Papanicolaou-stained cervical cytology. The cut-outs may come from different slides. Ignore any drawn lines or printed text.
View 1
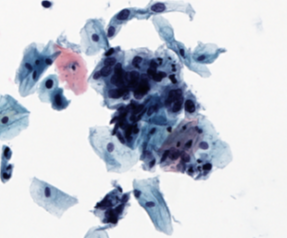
Read as HSIL.
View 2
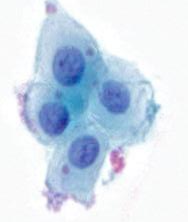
Interpretation: squamous metaplasia.
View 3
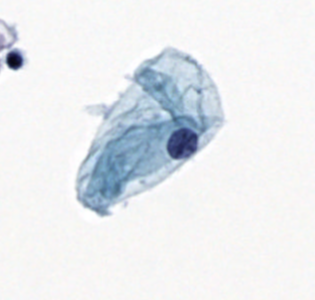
This shows intermediate squamous cell(s).
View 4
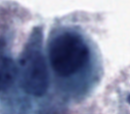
Parabasal cell(s). Category: normal cellular component.
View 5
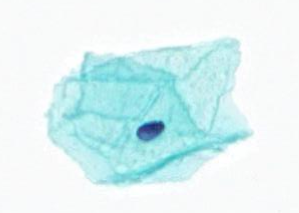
The finding here is superficial squamous cell(s).
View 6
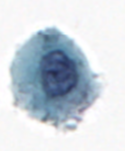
The finding here is parabasal cell(s).
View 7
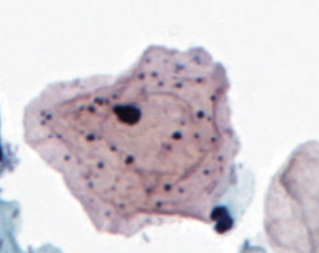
Read as superficial squamous cell(s).
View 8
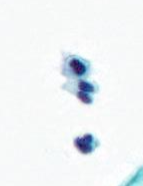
Interpretation: neutrophil(s).